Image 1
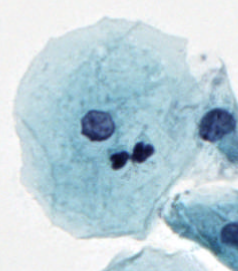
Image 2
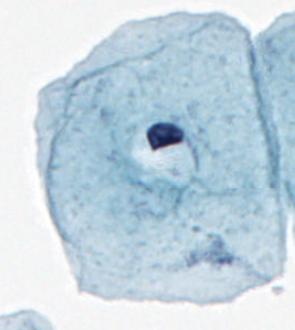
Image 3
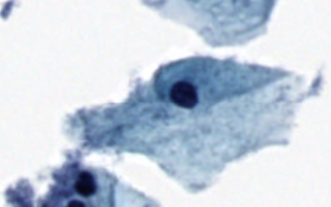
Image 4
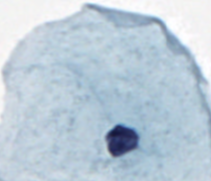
Papanicolaou-stained cervical cytology.
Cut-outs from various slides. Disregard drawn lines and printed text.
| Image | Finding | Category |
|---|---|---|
| 1 | intermediate squamous cell(s) | normal cellular component |
| 2 | intermediate squamous cell(s) | normal cellular component |
| 3 | superficial squamous cell(s) | normal cellular component |
| 4 | superficial squamous cell(s) | normal cellular component |